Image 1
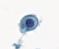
Pap test, light microscopy.
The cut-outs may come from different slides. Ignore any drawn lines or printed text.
Seen here: parabasal cell(s) (category: normal cellular component).
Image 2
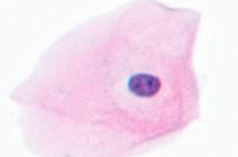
Read as superficial squamous cell(s).
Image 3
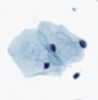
Read as superficial squamous cell(s).